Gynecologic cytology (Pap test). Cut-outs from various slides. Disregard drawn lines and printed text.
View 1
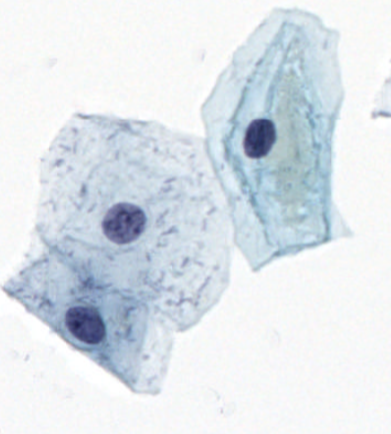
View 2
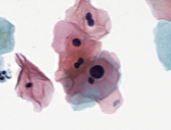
View 1: intermediate squamous cell(s)
View 2: LSIL